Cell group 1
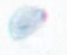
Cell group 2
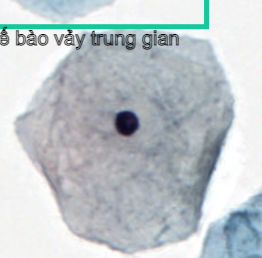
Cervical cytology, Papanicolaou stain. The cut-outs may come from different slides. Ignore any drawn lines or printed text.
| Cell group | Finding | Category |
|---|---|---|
| 1 | Trichomonas vaginalis | organism |
| 2 | superficial squamous cell(s) | normal cellular component |